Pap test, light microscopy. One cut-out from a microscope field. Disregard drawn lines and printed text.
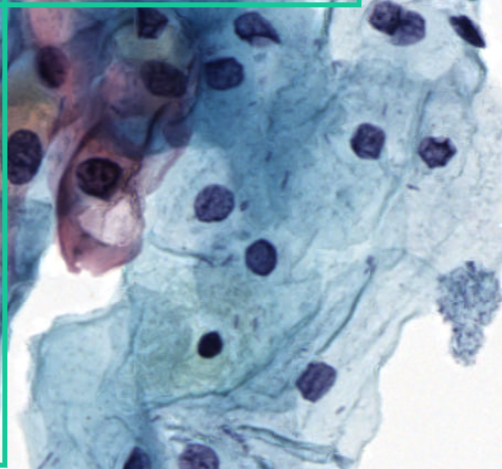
Finding: intermediate squamous cell(s)
Category: normal cellular component